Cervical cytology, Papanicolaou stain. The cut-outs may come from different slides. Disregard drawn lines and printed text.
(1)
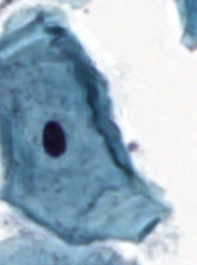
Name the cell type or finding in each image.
Superficial squamous cell(s).
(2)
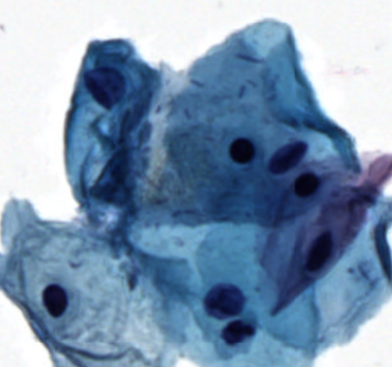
The finding here is intermediate squamous cell(s).
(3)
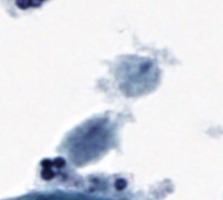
Seen here: Trichomonas vaginalis (category: organism).
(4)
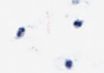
Read as neutrophil(s).
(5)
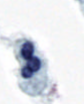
This shows neutrophil(s).